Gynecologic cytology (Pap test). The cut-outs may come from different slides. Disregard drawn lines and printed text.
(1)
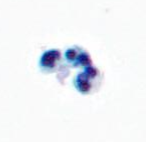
Neutrophil(s).
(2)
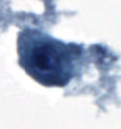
Seen here: parabasal cell(s) (category: normal cellular component).